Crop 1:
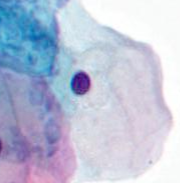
Pap test, light microscopy.
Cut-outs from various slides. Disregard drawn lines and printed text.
This shows superficial squamous cell(s).
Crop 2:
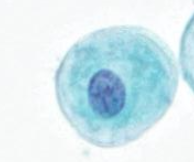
Interpretation: squamous metaplasia.
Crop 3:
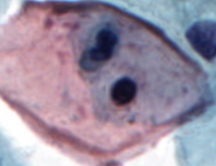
Read as superficial squamous cell(s).
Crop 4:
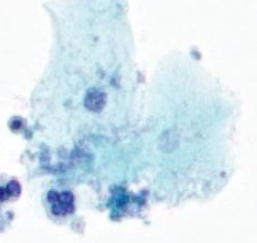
Seen here: shift in flora suggestive of bacterial vaginosis (category: organism).
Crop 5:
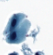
Squamous metaplasia.
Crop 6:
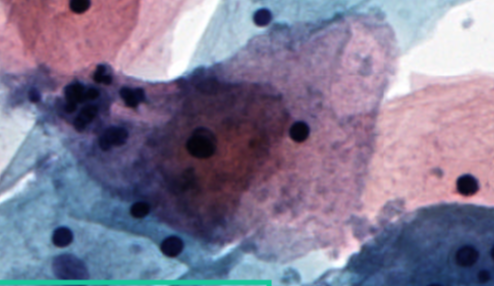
Interpretation: shift in flora suggestive of bacterial vaginosis.
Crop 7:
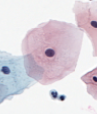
Superficial squamous cell(s). Category: normal cellular component.
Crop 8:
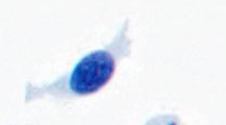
Endocervical cell(s). Category: normal cellular component.